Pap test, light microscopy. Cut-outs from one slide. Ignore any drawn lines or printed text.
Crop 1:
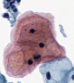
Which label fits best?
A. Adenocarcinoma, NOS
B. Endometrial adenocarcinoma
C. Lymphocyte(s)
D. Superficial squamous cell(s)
D. Superficial squamous cell(s)
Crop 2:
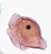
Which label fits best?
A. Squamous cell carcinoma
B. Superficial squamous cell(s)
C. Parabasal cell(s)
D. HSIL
B. Superficial squamous cell(s)
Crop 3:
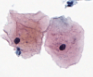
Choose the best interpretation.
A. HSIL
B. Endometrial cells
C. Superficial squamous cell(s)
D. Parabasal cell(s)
C. Superficial squamous cell(s)